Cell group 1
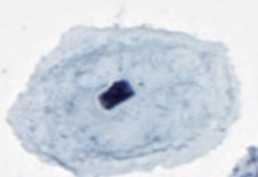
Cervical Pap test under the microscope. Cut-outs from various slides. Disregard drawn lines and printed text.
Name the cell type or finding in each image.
Interpretation: superficial squamous cell(s).
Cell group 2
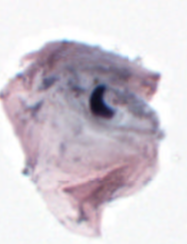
This shows superficial squamous cell(s).
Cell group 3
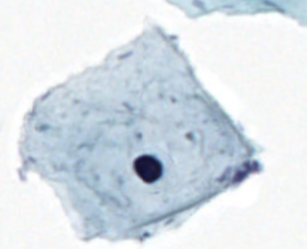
This shows superficial squamous cell(s).
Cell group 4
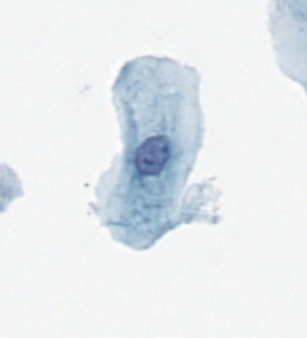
This shows intermediate squamous cell(s).